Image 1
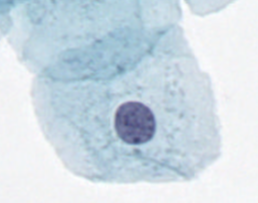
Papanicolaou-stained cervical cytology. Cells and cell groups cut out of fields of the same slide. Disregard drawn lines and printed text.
This shows intermediate squamous cell(s).
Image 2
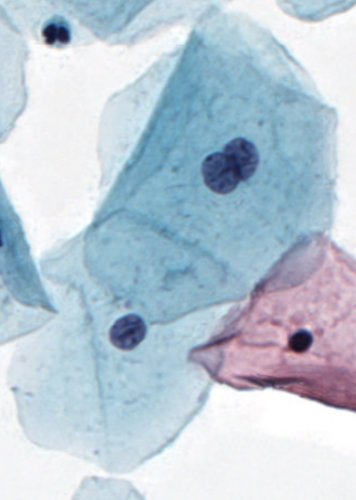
Intermediate squamous cell(s).
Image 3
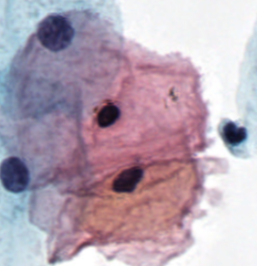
Read as superficial squamous cell(s).